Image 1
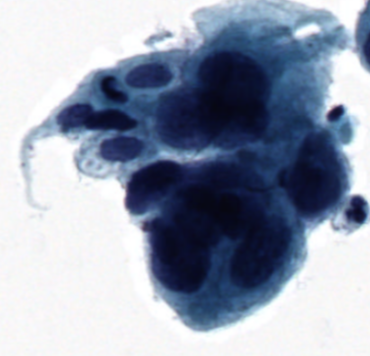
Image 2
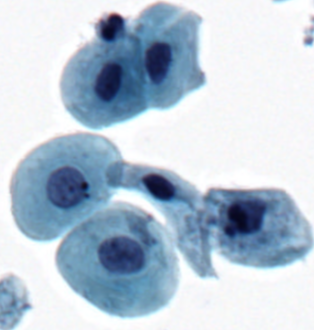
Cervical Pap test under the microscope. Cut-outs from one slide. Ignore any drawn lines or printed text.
Image 1: high-grade squamous intraepithelial lesion (HSIL)
Image 2: parabasal cell(s)